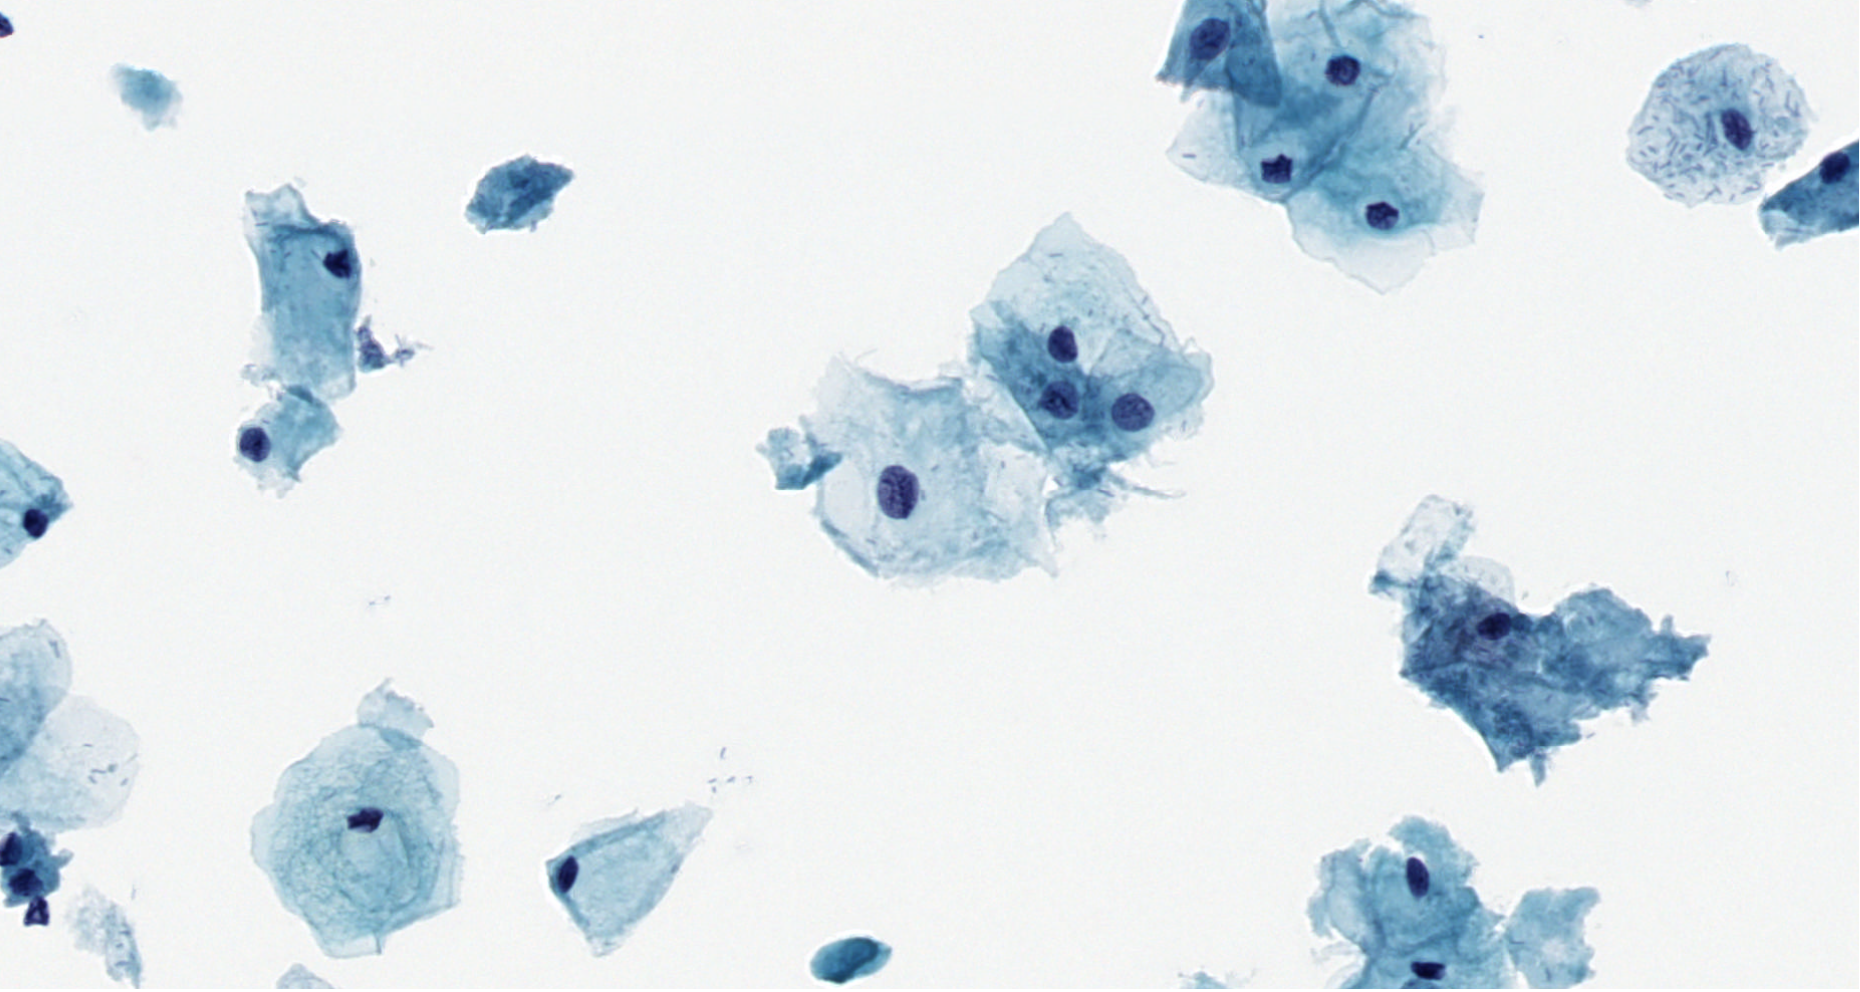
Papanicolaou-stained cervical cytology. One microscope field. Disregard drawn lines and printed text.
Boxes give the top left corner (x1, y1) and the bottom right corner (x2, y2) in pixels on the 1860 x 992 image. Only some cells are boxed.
- x1=204, y1=688, x2=505, y2=959: superficial squamous cell(s)
- x1=778, y1=291, x2=1108, y2=626: intermediate squamous cell(s)